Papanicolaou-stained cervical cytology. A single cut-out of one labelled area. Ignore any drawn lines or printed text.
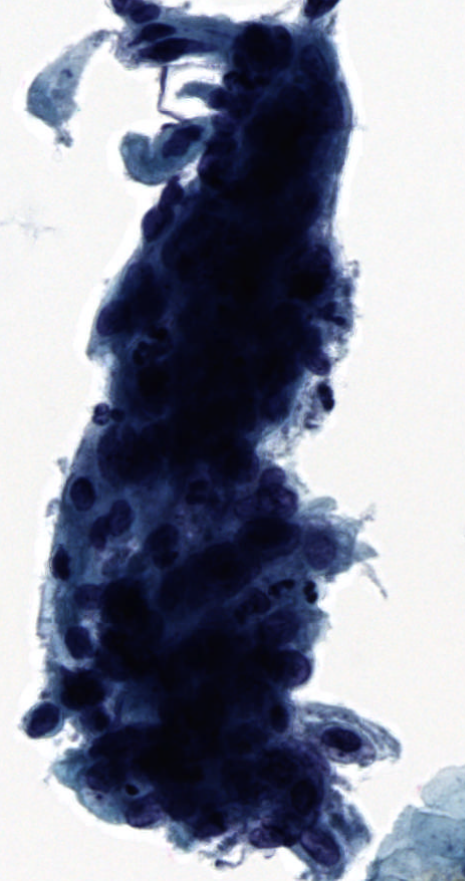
Interpretation: high-grade squamous intraepithelial lesion (HSIL).